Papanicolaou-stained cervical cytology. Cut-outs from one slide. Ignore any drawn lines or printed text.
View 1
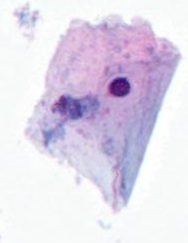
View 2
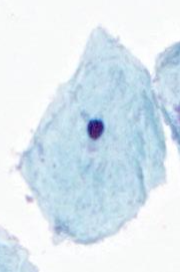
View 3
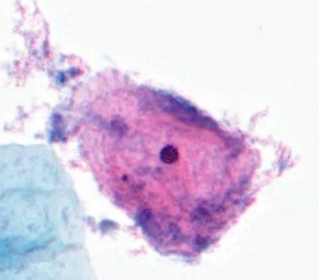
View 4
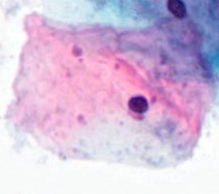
View 1: superficial squamous cell(s)
View 2: superficial squamous cell(s)
View 3: Gardnerella vaginalis
View 4: superficial squamous cell(s)